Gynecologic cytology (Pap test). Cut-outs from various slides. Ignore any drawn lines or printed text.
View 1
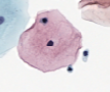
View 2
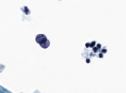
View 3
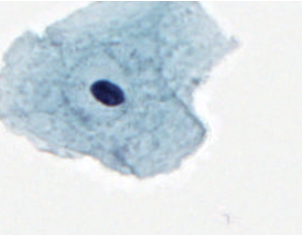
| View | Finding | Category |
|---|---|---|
| 1 | superficial squamous cell(s) | normal cellular component |
| 2 | neutrophil(s) | - |
| 3 | intermediate squamous cell(s) | normal cellular component |